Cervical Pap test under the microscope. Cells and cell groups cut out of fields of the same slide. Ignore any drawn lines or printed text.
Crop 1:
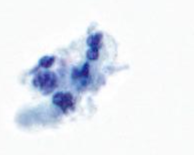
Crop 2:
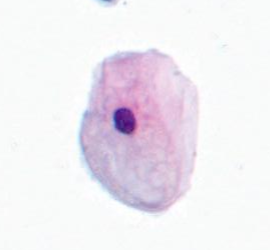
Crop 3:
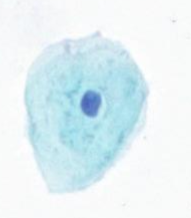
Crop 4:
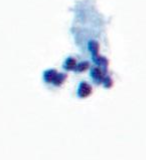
Crop 1: neutrophil(s)
Crop 2: superficial squamous cell(s)
Crop 3: intermediate squamous cell(s)
Crop 4: neutrophil(s)